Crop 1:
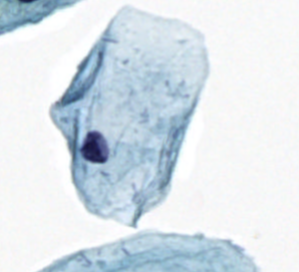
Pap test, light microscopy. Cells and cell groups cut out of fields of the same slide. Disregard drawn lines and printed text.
Finding: intermediate squamous cell(s)
Category: normal cellular component
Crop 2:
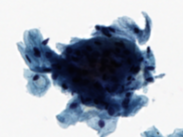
Finding: squamous cell(s) with repair
Category: non-neoplastic finding